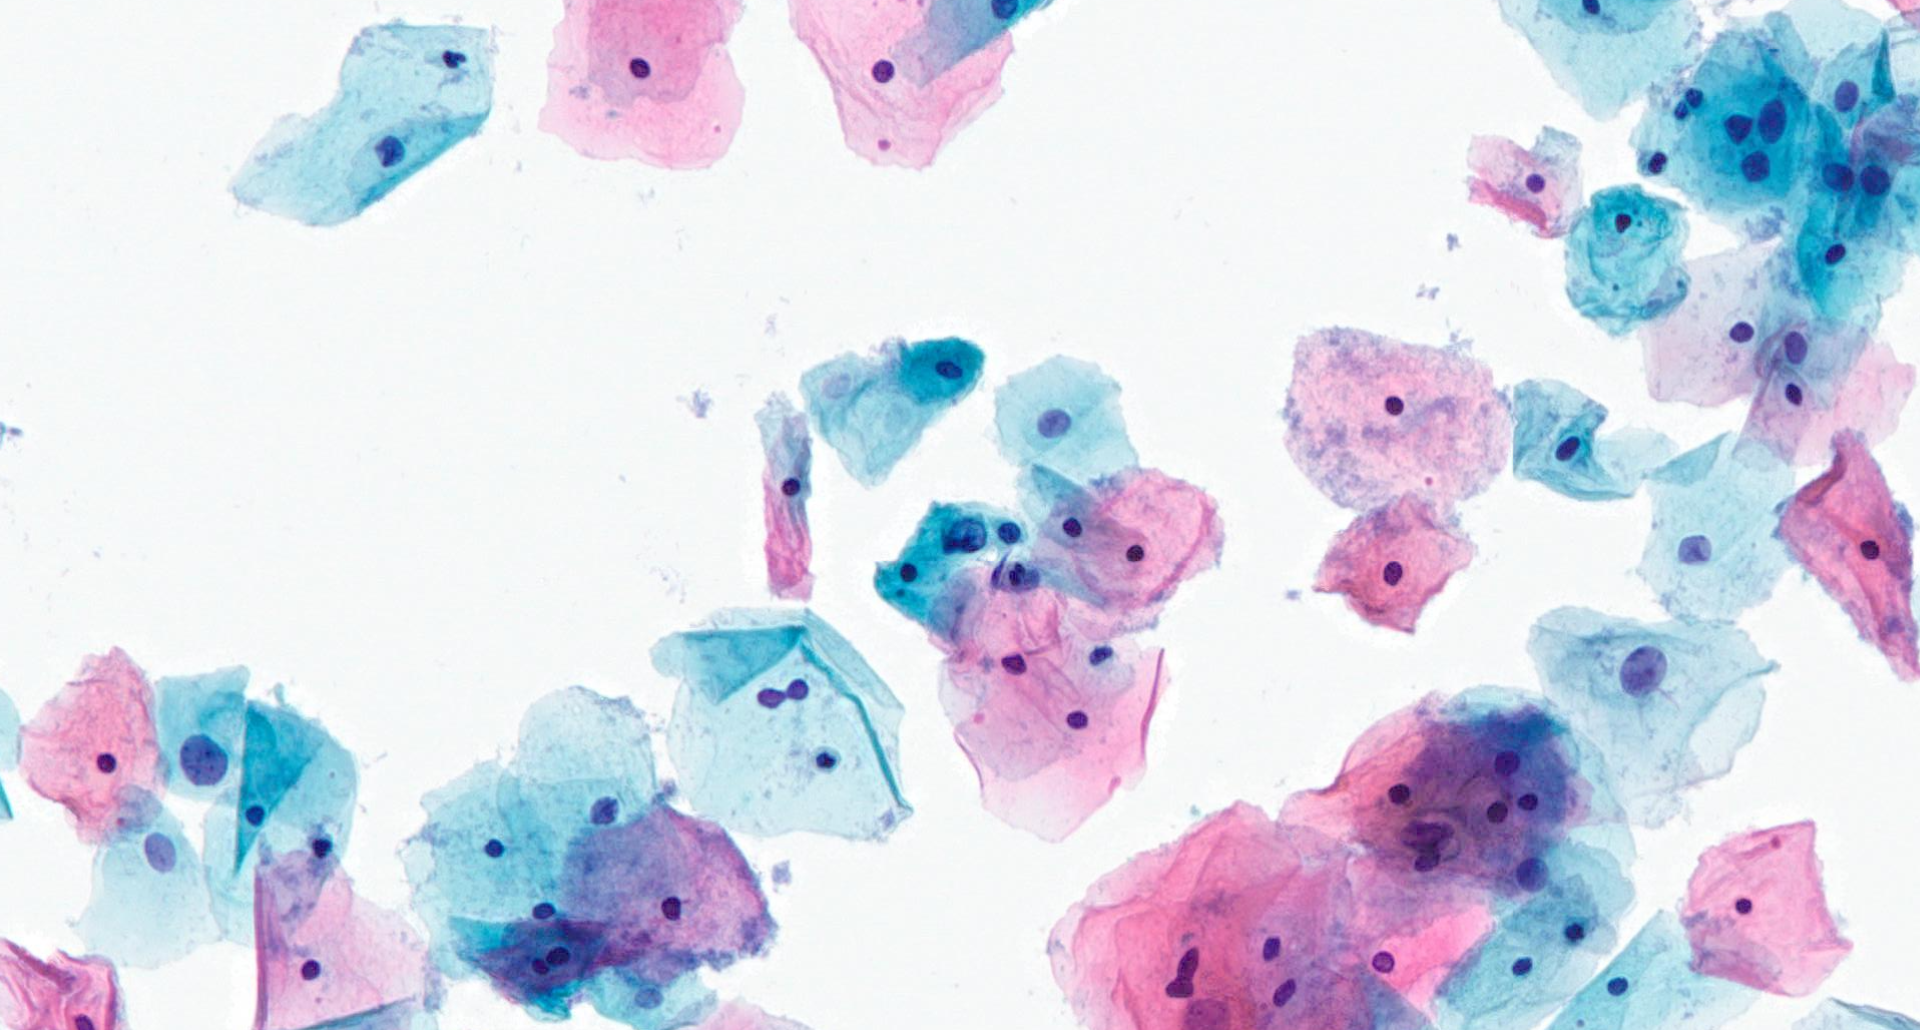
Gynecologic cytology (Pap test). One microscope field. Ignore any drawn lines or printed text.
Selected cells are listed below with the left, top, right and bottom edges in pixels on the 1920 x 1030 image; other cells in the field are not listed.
- left=708, top=311, right=1002, bottom=602: superficial squamous cell(s)
- left=1259, top=304, right=1658, bottom=636: superficial squamous cell(s)
- left=1514, top=593, right=1782, bottom=825: intermediate squamous cell(s)